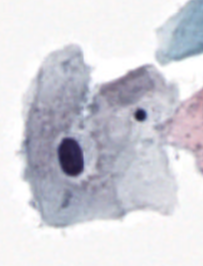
Papanicolaou-stained cervical cytology.
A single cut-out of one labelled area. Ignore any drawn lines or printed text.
Seen here: superficial squamous cell(s) (category: normal cellular component).